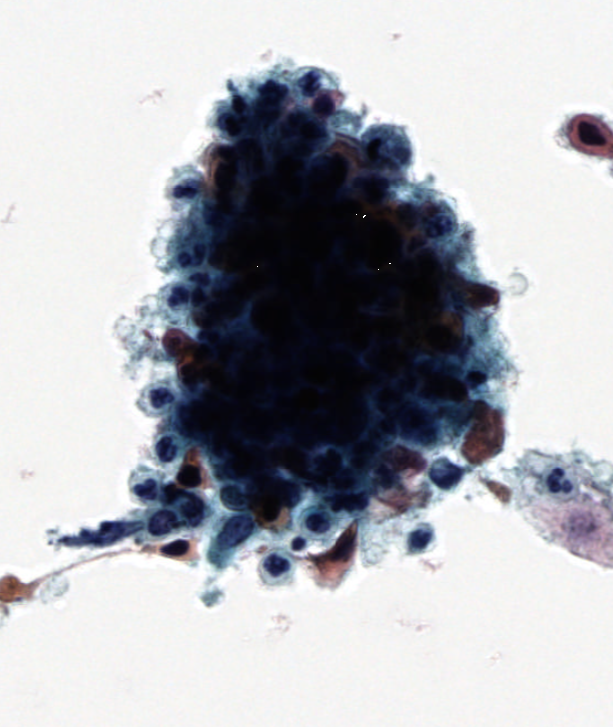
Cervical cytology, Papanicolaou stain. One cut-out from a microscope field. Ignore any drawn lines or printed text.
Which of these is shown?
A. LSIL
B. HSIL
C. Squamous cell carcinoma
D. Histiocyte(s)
C. Squamous cell carcinoma